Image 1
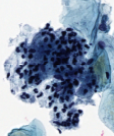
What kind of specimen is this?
Cervical cytology, Papanicolaou stain.
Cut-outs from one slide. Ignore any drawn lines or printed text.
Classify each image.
Read as neutrophil(s).
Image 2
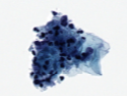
Neutrophil(s).
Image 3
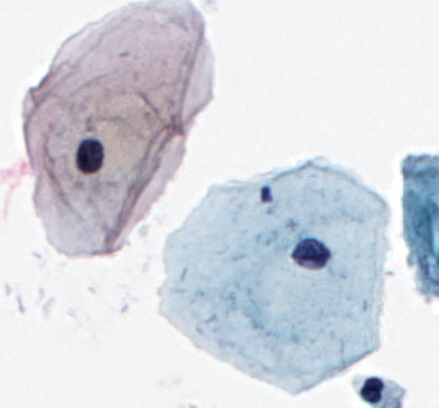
The finding here is superficial squamous cell(s).
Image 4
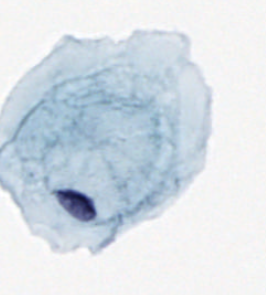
Interpretation: intermediate squamous cell(s).
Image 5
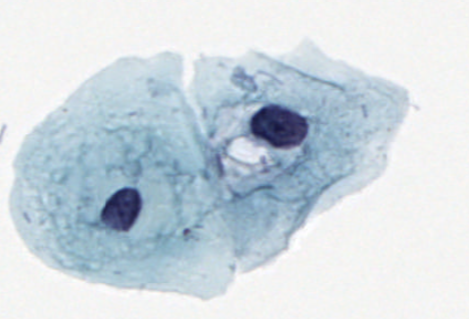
Read as intermediate squamous cell(s).
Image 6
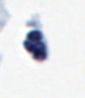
Read as neutrophil(s).